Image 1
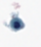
Cervical Pap test under the microscope.
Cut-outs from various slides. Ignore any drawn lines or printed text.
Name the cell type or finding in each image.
Parabasal cell(s).
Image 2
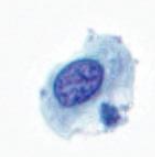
Interpretation: ASC-H.
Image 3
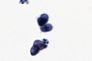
This shows HSIL.
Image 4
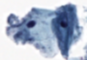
Read as Gardnerella vaginalis.